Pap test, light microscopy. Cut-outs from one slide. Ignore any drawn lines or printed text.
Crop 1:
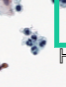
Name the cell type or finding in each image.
Read as polymorphonuclear neutrophil(s).
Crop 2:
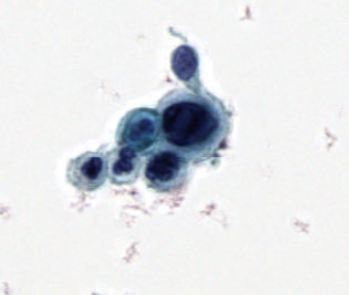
The finding here is high-grade squamous intraepithelial lesion (HSIL).
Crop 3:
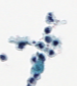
Read as polymorphonuclear neutrophil(s).